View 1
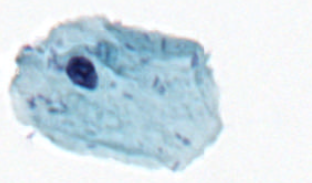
Gynecologic cytology (Pap test).
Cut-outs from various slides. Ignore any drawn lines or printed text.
Intermediate squamous cell(s). Category: normal cellular component.
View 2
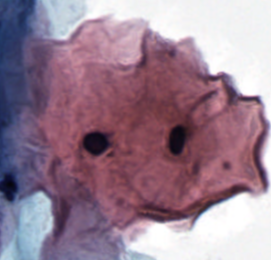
The finding here is superficial squamous cell(s).
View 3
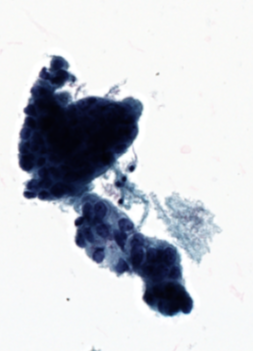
This shows endometrial cells.
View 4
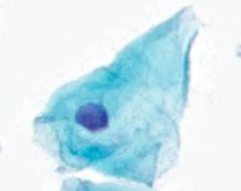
Intermediate squamous cell(s).